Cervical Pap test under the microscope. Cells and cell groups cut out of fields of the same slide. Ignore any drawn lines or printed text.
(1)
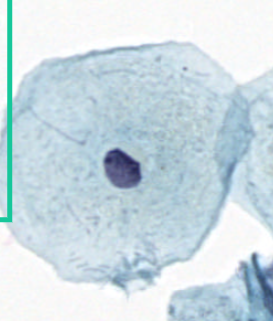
{"finding": "intermediate squamous cell(s)", "category": "normal cellular component"}
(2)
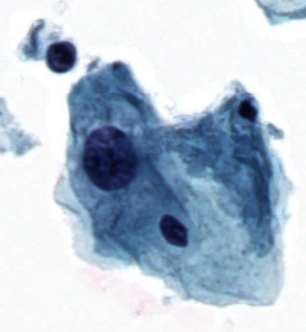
{"finding": "LSIL", "category": "epithelial cell abnormality, squamous"}
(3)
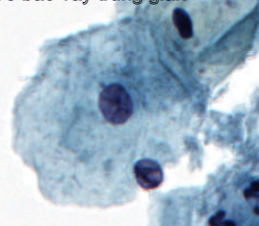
{"finding": "intermediate squamous cell(s)", "category": "normal cellular component"}
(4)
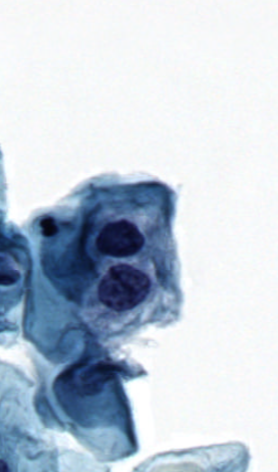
{"finding": "LSIL", "category": "epithelial cell abnormality, squamous"}
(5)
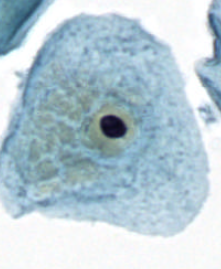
{"finding": "superficial squamous cell(s)", "category": "normal cellular component"}